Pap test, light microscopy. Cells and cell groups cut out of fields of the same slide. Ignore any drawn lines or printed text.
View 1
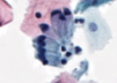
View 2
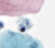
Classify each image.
View 1: endocervical cell(s)
View 2: Trichomonas vaginalis